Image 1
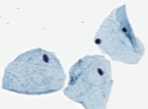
Pap test, light microscopy.
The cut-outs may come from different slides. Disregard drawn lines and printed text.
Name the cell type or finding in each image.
Superficial squamous cell(s). Category: normal cellular component.
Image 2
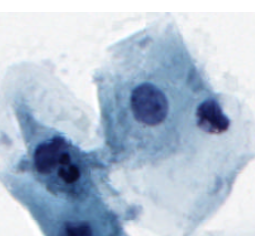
Read as intermediate squamous cell(s).
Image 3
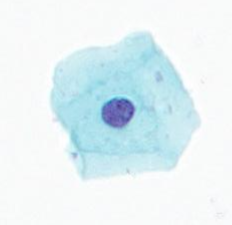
This shows intermediate squamous cell(s).
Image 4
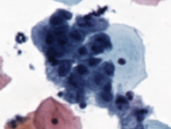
The finding here is endocervical cell(s).
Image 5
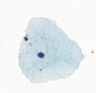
The finding here is superficial squamous cell(s).
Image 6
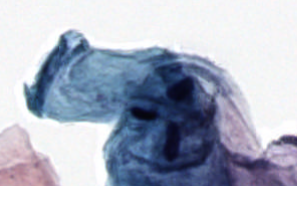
Read as intermediate squamous cell(s).
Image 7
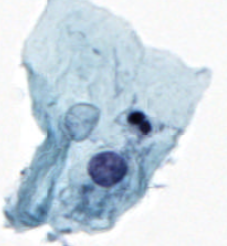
Intermediate squamous cell(s). Category: normal cellular component.
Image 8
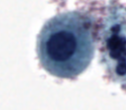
Basal cell(s).